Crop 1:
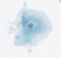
Gynecologic cytology (Pap test).
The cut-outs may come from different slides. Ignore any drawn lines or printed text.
Finding: squamous cell(s) with a perinuclear halo
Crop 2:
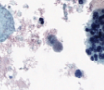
Finding: Trichomonas vaginalis
Category: organism
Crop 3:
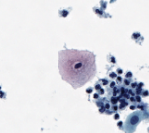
Finding: squamous cell(s) with a perinuclear halo
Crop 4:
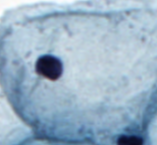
Finding: superficial squamous cell(s)
Category: normal cellular component
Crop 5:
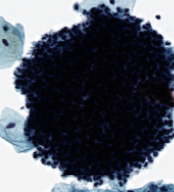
Finding: neutrophil(s)
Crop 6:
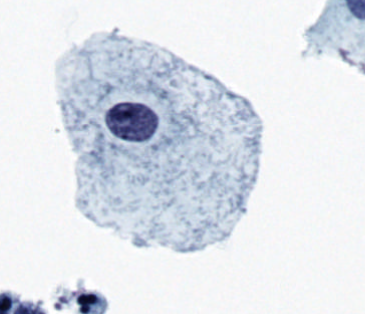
Finding: intermediate squamous cell(s)
Category: normal cellular component
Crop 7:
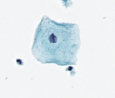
Finding: intermediate squamous cell(s)
Category: normal cellular component
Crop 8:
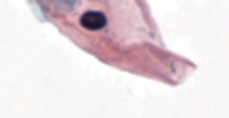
Finding: superficial squamous cell(s)
Category: normal cellular component